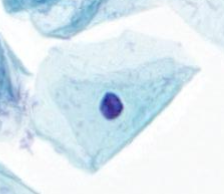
Gynecologic cytology (Pap test).
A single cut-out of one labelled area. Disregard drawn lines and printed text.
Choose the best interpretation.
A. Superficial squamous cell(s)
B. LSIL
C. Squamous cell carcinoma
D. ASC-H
B. LSIL